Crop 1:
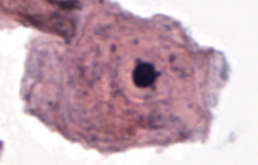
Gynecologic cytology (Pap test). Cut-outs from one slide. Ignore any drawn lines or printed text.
Superficial squamous cell(s).
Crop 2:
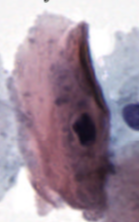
Superficial squamous cell(s). Category: normal cellular component.
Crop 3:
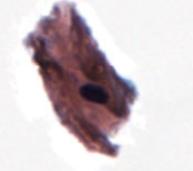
The finding here is superficial squamous cell(s).
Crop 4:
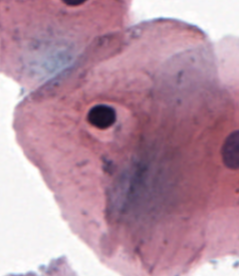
Seen here: superficial squamous cell(s) (category: normal cellular component).
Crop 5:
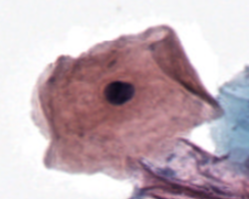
The finding here is superficial squamous cell(s).